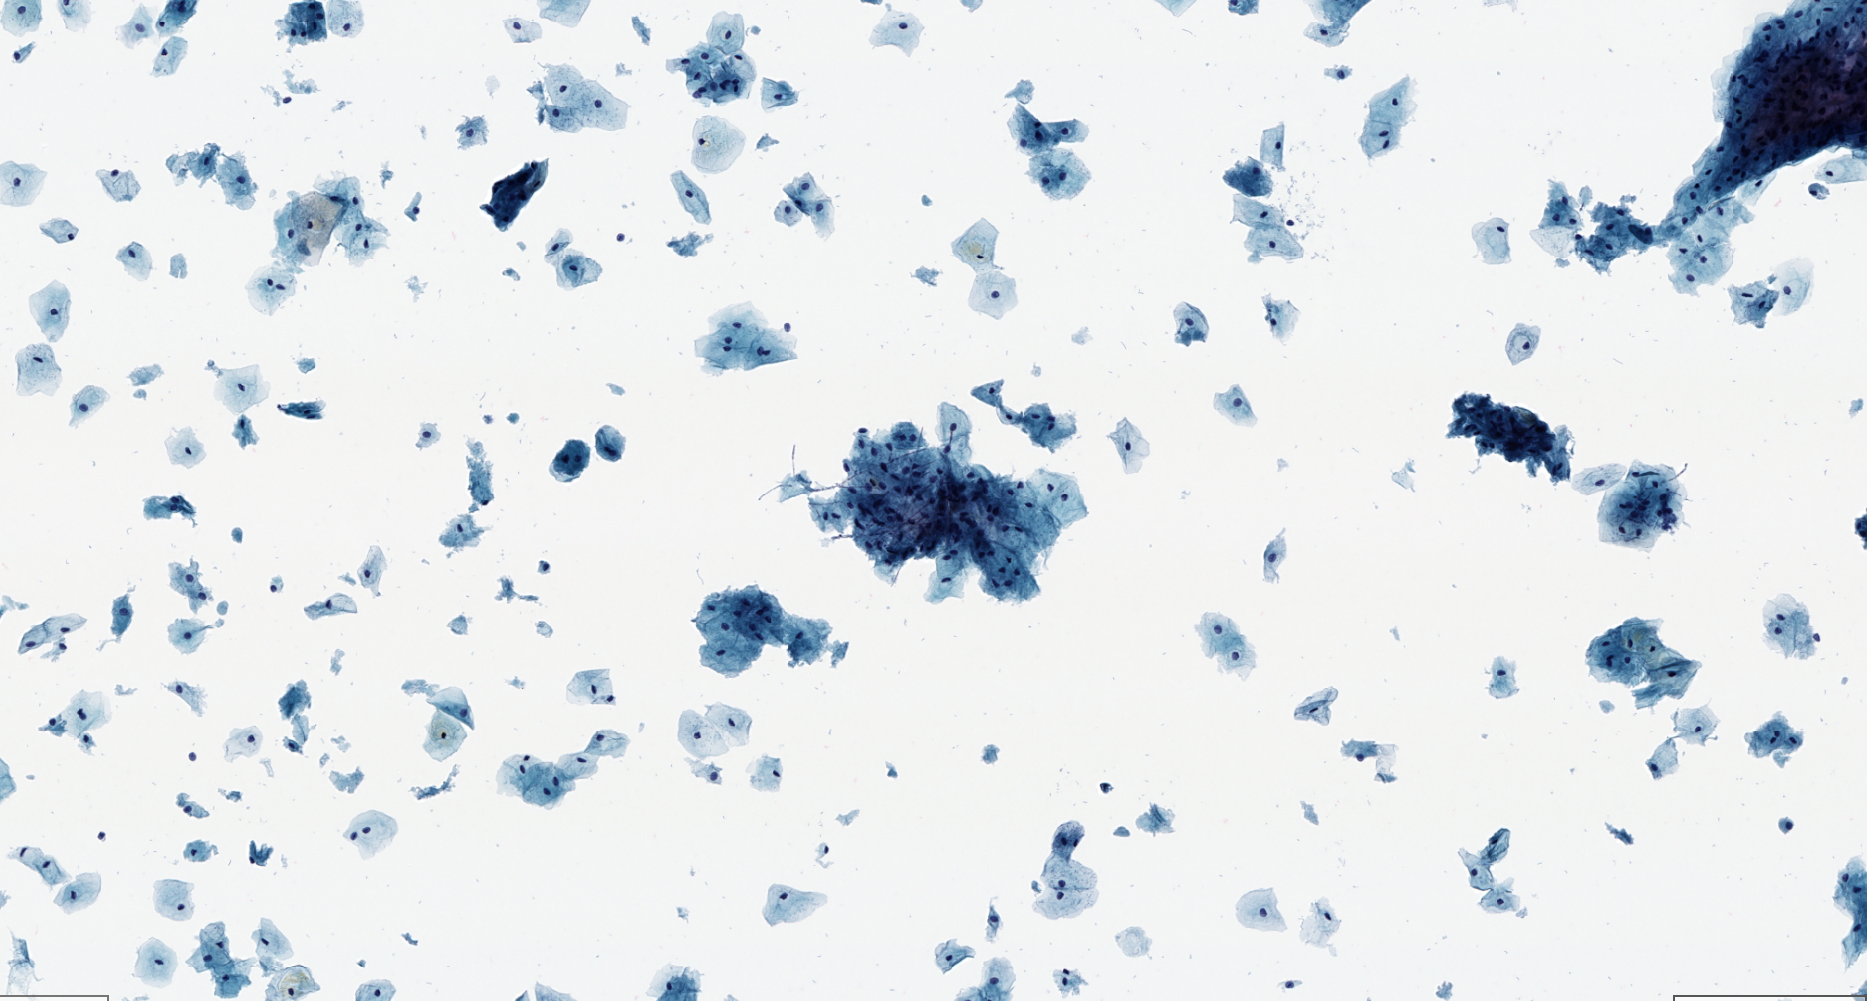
Gynecologic cytology (Pap test).
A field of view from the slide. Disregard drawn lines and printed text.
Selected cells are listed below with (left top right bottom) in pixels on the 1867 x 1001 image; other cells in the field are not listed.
- (527 41 638 164): intermediate squamous cell(s)
- (754 398 1014 591): fungal organisms morphologically consistent with Candida spp.
- (1609 440 1702 535): fungal organisms morphologically consistent with Candida spp.